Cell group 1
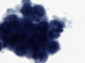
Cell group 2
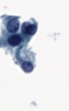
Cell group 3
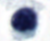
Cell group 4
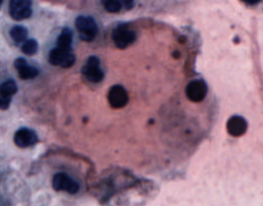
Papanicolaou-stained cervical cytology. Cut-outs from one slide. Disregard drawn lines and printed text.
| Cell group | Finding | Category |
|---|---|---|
| 1 | endometrial cells | - |
| 2 | ASC-H | epithelial cell abnormality, squamous |
| 3 | lymphocyte(s) | - |
| 4 | superficial squamous cell(s) | normal cellular component |